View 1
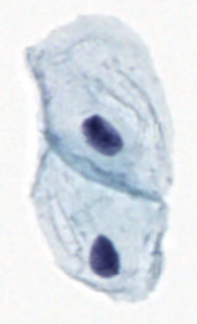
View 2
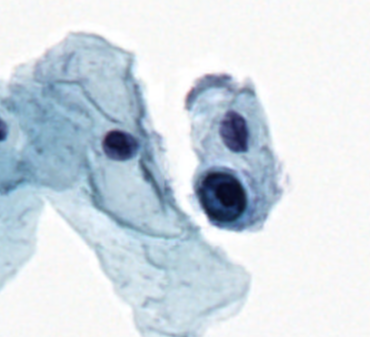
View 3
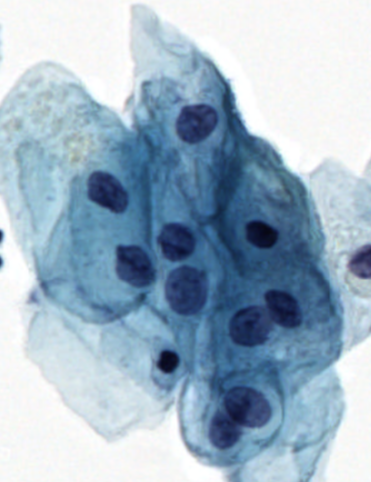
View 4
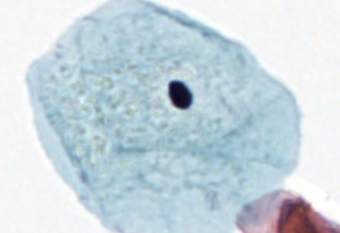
Cervical cytology, Papanicolaou stain.
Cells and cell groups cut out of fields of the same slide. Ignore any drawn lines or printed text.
{"view_1": "intermediate squamous cell(s)", "view_2": "LSIL", "view_3": "intermediate squamous cell(s)", "view_4": "superficial squamous cell(s)"}